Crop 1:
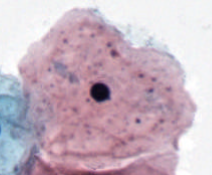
Pap test, light microscopy.
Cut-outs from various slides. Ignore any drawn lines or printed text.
Finding: superficial squamous cell(s)
Category: normal cellular component
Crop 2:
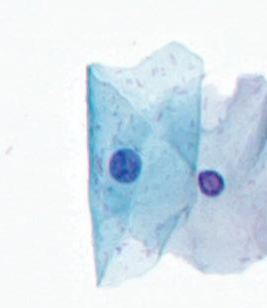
Finding: intermediate squamous cell(s)
Category: normal cellular component
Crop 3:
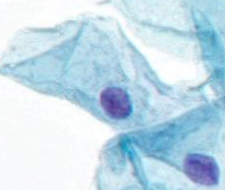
Finding: intermediate squamous cell(s)
Category: normal cellular component
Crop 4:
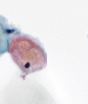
Finding: superficial squamous cell(s)
Category: normal cellular component
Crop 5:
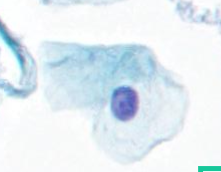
Finding: atypical squamous cells of undetermined significance (ASC-US)
Category: epithelial cell abnormality, squamous
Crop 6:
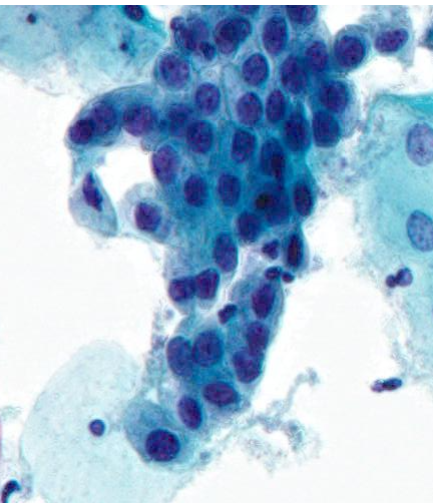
Finding: endocervical cell(s)
Category: normal cellular component